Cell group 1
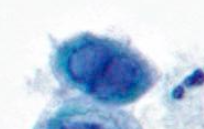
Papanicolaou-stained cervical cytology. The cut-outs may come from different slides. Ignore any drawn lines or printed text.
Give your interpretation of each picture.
HSV-infected cell(s). Category: organism.
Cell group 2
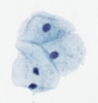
Read as superficial squamous cell(s).
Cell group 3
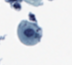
Squamous metaplasia. Category: non-neoplastic finding.
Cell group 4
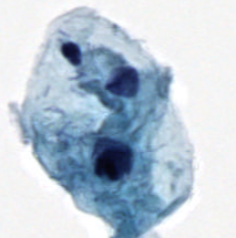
Superficial squamous cell(s).
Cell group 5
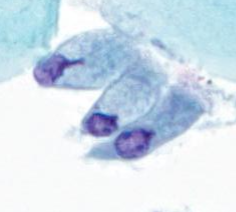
The finding here is endocervical cell(s).